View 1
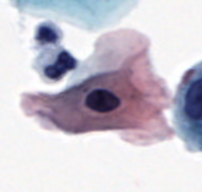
Cervical Pap test under the microscope.
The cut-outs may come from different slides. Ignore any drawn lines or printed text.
{"finding": "intermediate squamous cell(s)", "category": "normal cellular component"}
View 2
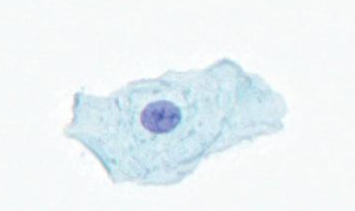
{"finding": "intermediate squamous cell(s)", "category": "normal cellular component"}
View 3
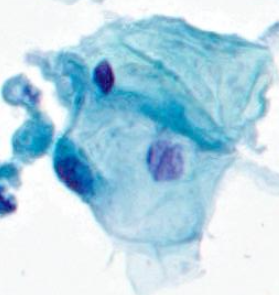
{"finding": "intermediate squamous cell(s)", "category": "normal cellular component"}
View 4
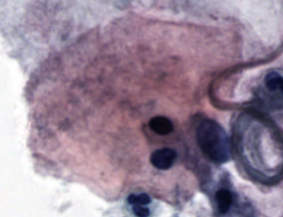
{"finding": "superficial squamous cell(s)", "category": "normal cellular component"}
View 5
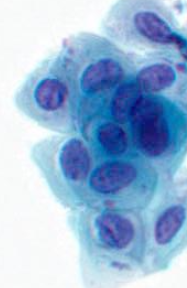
{"finding": "parabasal cell(s)", "category": "normal cellular component"}